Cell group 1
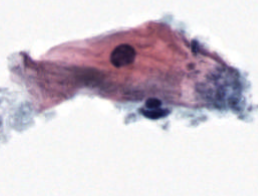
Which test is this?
Cervical cytology, Papanicolaou stain.
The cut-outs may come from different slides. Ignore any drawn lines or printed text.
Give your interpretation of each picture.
This shows superficial squamous cell(s).
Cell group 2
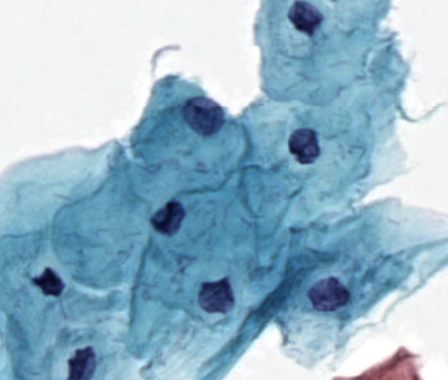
Intermediate squamous cell(s). Category: normal cellular component.
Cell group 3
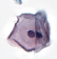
Read as superficial squamous cell(s).
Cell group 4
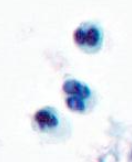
Read as polymorphonuclear neutrophil(s).
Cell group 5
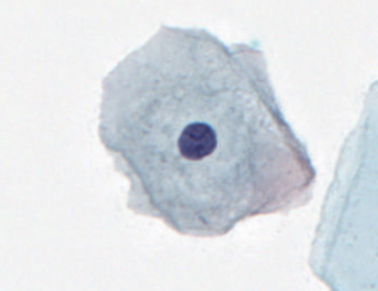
Interpretation: intermediate squamous cell(s).
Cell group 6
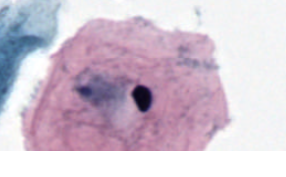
The finding here is Gardnerella vaginalis.